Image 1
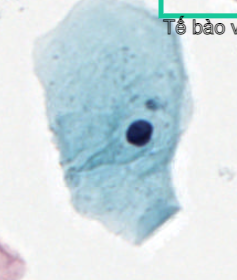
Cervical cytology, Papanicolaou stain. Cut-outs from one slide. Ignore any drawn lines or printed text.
Read as superficial squamous cell(s).
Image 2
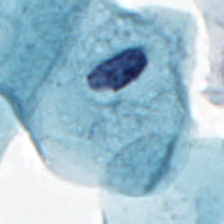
Read as intermediate squamous cell(s).
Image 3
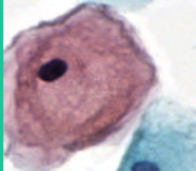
Read as superficial squamous cell(s).